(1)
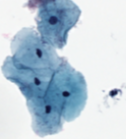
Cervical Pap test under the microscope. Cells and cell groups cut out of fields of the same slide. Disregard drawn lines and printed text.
Finding: superficial squamous cell(s)
Category: normal cellular component
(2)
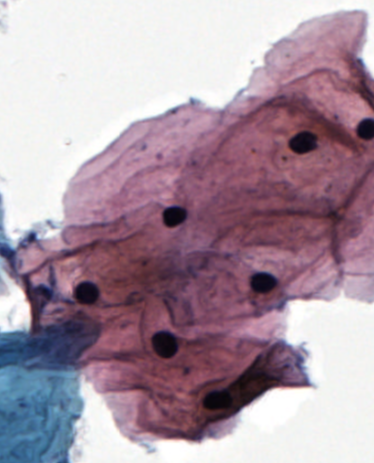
Finding: superficial squamous cell(s)
Category: normal cellular component
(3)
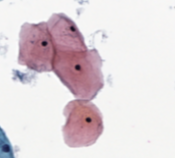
Finding: superficial squamous cell(s)
Category: normal cellular component
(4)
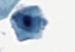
Finding: intermediate squamous cell(s)
Category: normal cellular component